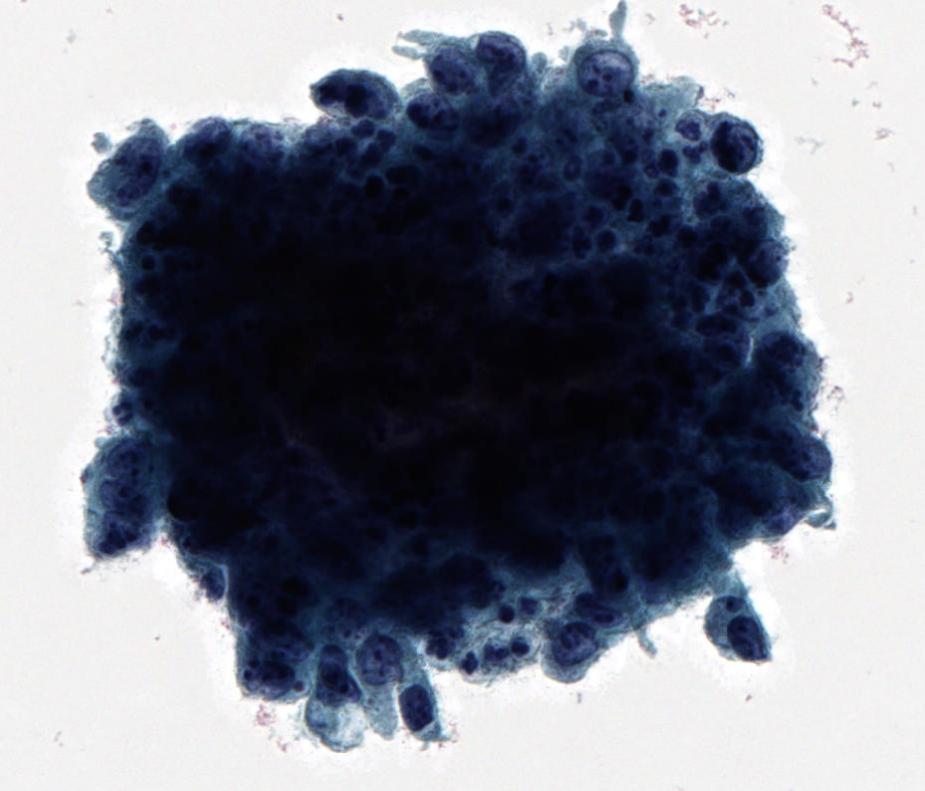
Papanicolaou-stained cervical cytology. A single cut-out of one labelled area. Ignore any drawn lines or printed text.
Read as high-grade squamous intraepithelial lesion (HSIL).